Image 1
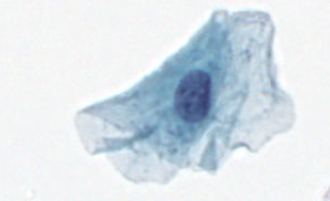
Cervical Pap test under the microscope.
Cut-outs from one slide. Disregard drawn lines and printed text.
Seen here: intermediate squamous cell(s) (category: normal cellular component).
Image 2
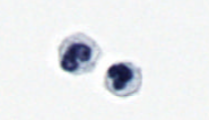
The finding here is polymorphonuclear neutrophil(s).
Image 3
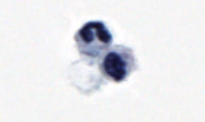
Read as polymorphonuclear neutrophil(s).